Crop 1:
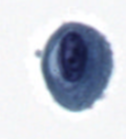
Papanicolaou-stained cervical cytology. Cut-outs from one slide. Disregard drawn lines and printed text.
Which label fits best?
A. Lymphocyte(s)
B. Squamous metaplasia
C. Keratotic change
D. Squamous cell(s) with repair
B. Squamous metaplasia
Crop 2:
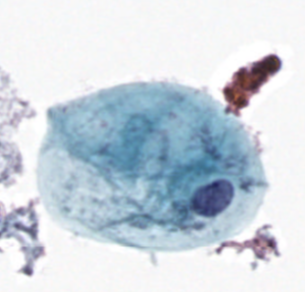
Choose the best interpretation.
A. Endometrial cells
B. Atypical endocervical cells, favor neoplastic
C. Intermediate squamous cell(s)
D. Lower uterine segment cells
C. Intermediate squamous cell(s)